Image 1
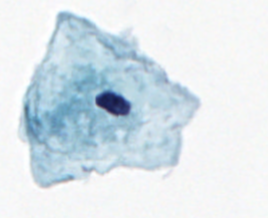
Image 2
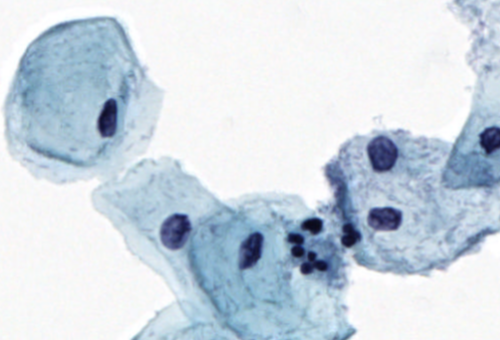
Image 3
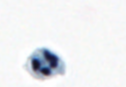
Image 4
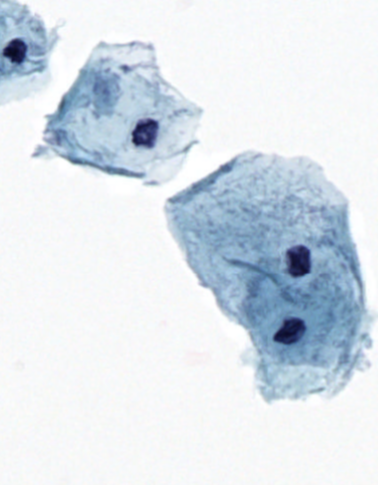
Pap test, light microscopy.
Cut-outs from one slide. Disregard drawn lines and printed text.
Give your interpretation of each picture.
Image 1: intermediate squamous cell(s)
Image 2: intermediate squamous cell(s)
Image 3: neutrophil(s)
Image 4: intermediate squamous cell(s)